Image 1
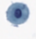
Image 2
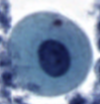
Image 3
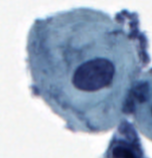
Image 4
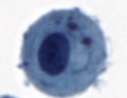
Cervical cytology, Papanicolaou stain.
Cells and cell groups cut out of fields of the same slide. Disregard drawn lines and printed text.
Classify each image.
Image 1: parabasal cell(s)
Image 2: parabasal cell(s)
Image 3: parabasal cell(s)
Image 4: parabasal cell(s)